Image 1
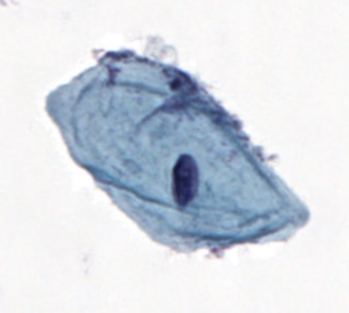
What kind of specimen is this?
Gynecologic cytology (Pap test).
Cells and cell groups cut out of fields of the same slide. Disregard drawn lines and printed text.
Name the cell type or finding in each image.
Interpretation: intermediate squamous cell(s).
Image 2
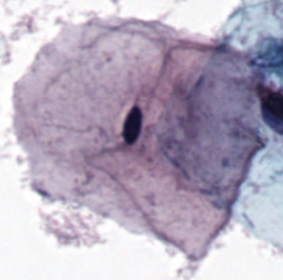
Seen here: superficial squamous cell(s) (category: normal cellular component).
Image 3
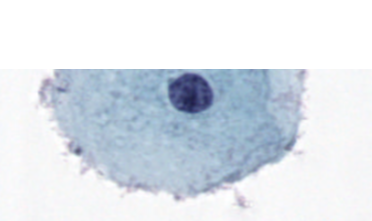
The finding here is intermediate squamous cell(s).
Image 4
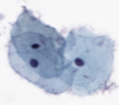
The finding here is intermediate squamous cell(s).
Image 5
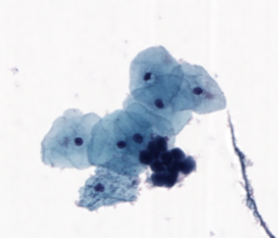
The finding here is intermediate squamous cell(s).